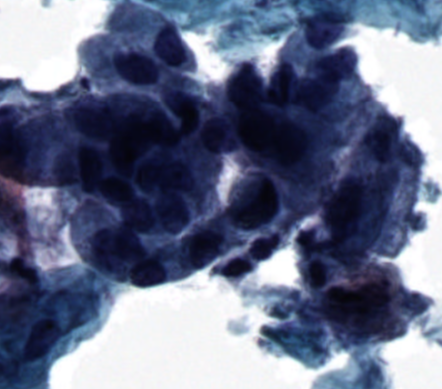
Cervical cytology, Papanicolaou stain.
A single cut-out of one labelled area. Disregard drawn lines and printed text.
Finding: endocervical glandular cell(s)
Category: normal cellular component